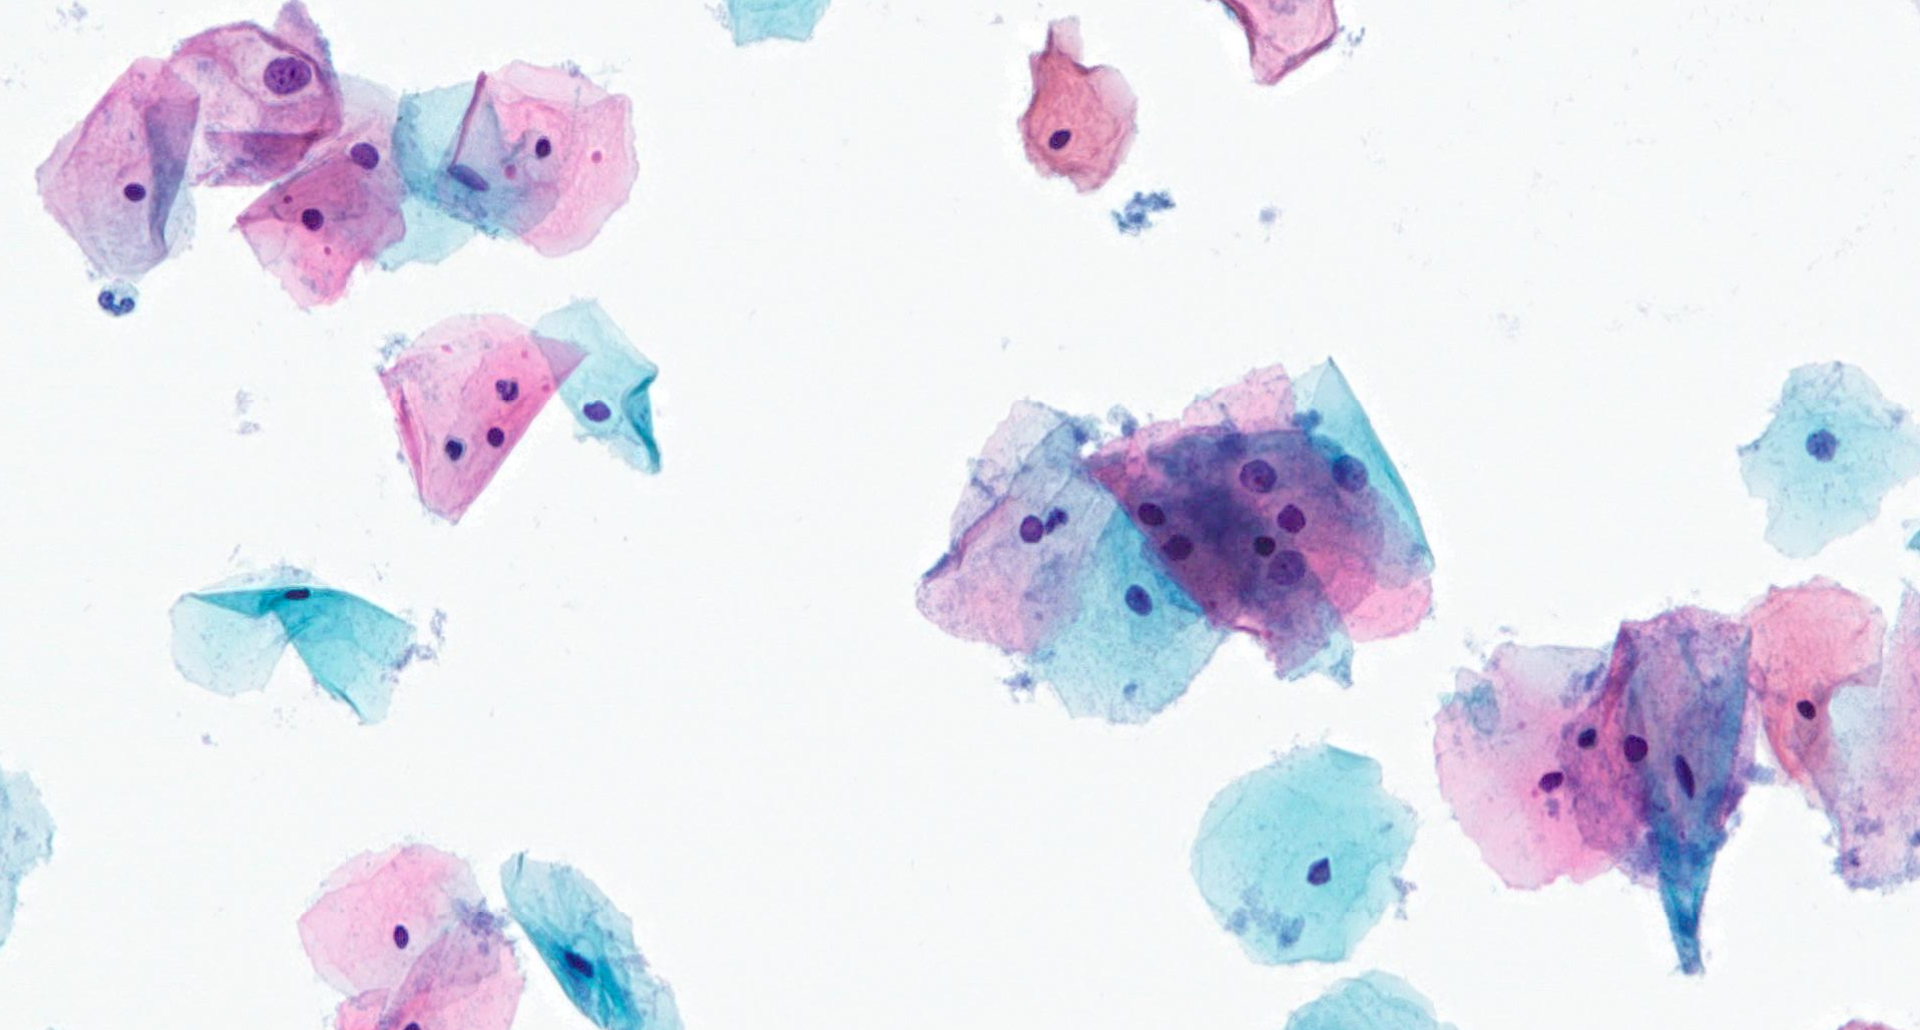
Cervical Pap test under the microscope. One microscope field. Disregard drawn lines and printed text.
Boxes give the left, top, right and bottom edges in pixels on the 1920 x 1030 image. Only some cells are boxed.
Superficial squamous cell(s) at left=122, top=530, right=498, bottom=769
Atypical squamous cells of undetermined significance (ASC-US) at left=124, top=11, right=361, bottom=212
Superficial squamous cell(s) at left=891, top=275, right=1444, bottom=733
Superficial squamous cell(s) at left=986, top=18, right=1178, bottom=209
Superficial squamous cell(s) at left=1157, top=719, right=1437, bottom=1030
Superficial squamous cell(s) at left=1401, top=561, right=1906, bottom=974